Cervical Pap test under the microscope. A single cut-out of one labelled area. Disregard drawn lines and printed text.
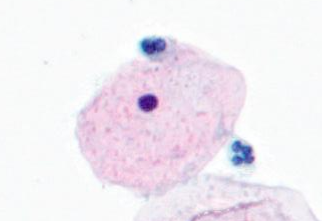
Seen here: superficial squamous cell(s) (category: normal cellular component).